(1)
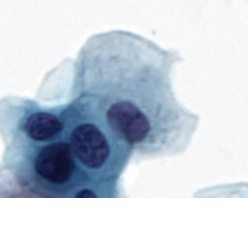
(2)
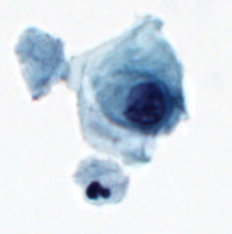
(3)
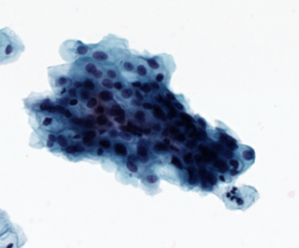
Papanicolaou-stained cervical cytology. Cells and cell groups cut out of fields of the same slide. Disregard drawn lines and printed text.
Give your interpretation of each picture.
Image 1: intermediate squamous cell(s)
Image 2: intermediate squamous cell(s)
Image 3: ASC-US